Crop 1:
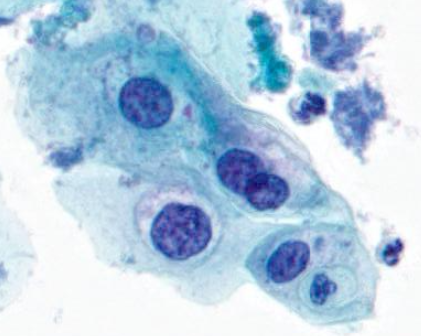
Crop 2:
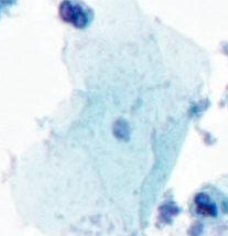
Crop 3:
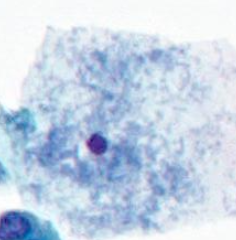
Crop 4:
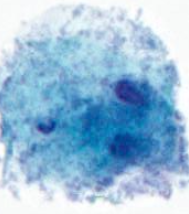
Papanicolaou-stained cervical cytology.
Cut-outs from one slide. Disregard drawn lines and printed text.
Crop 1: LSIL
Crop 2: superficial squamous cell(s)
Crop 3: Gardnerella vaginalis (shift in flora suggestive of bacterial vaginosis)
Crop 4: Gardnerella vaginalis (shift in flora suggestive of bacterial vaginosis)